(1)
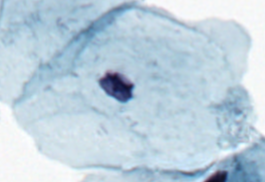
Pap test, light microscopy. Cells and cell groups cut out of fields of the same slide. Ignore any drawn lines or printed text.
{"finding": "superficial squamous cell(s)", "category": "normal cellular component"}
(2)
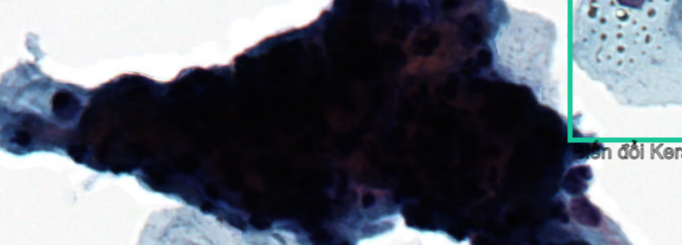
{"finding": "neutrophil(s)"}
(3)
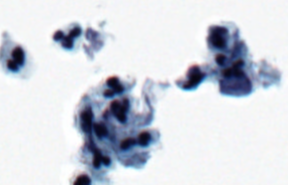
{"finding": "neutrophil(s)"}
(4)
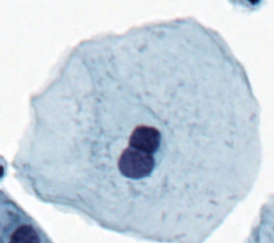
{"finding": "intermediate squamous cell(s)", "category": "normal cellular component"}
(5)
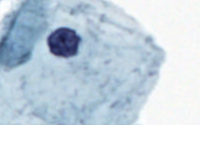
{"finding": "intermediate squamous cell(s)", "category": "normal cellular component"}
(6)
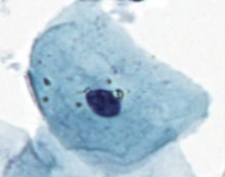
{"finding": "intermediate squamous cell(s)", "category": "normal cellular component"}
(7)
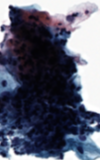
{"finding": "neutrophil(s)"}
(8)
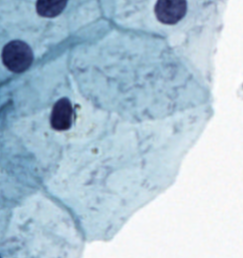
{"finding": "superficial squamous cell(s)", "category": "normal cellular component"}